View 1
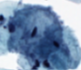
Pap test, light microscopy.
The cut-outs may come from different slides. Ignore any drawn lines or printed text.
{"finding": "Gardnerella vaginalis", "category": "organism"}
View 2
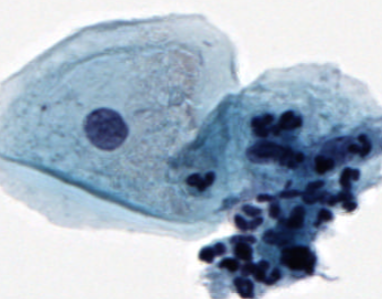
{"finding": "intermediate squamous cell(s)", "category": "normal cellular component"}
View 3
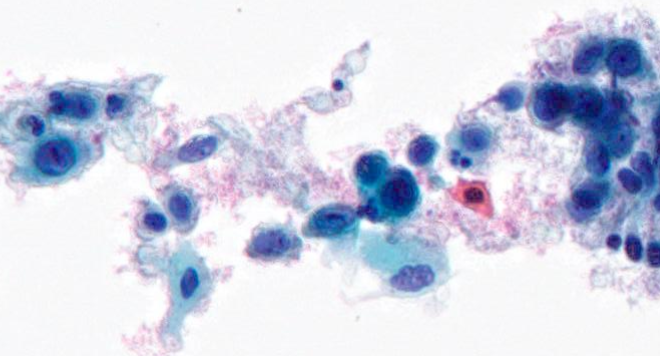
{"finding": "squamous cell carcinoma", "category": "epithelial cell abnormality, squamous"}
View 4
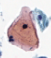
{"finding": "superficial squamous cell(s)", "category": "normal cellular component"}
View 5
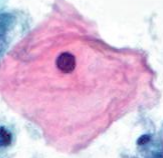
{"finding": "superficial squamous cell(s)", "category": "normal cellular component"}